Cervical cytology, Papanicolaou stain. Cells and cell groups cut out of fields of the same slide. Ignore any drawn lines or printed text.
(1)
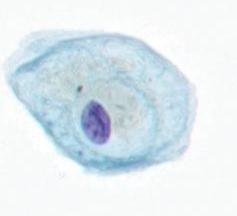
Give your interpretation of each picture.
Intermediate squamous cell(s).
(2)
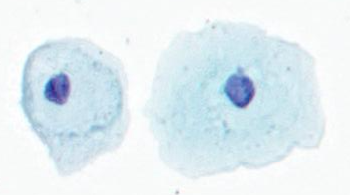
The finding here is intermediate squamous cell(s).
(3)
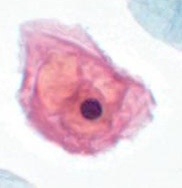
The finding here is superficial squamous cell(s).
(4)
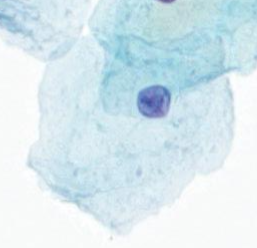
Read as intermediate squamous cell(s).
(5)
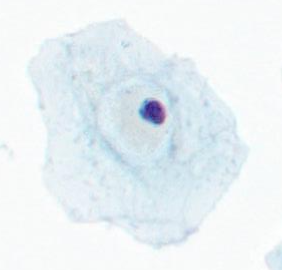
Superficial squamous cell(s).
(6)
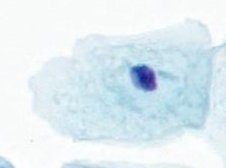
Intermediate squamous cell(s).
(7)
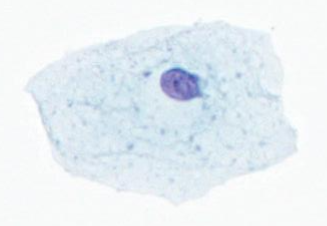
Interpretation: intermediate squamous cell(s).
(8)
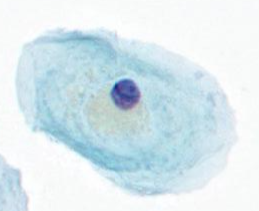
The finding here is intermediate squamous cell(s).